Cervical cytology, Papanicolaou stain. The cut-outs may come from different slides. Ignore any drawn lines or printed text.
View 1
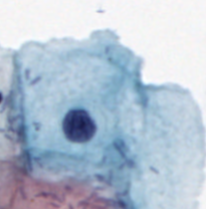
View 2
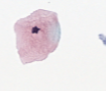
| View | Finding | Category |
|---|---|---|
| 1 | intermediate squamous cell(s) | normal cellular component |
| 2 | superficial squamous cell(s) | normal cellular component |